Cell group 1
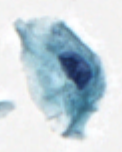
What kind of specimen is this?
Cervical cytology, Papanicolaou stain.
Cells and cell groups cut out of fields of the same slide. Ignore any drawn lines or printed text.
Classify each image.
Intermediate squamous cell(s). Category: normal cellular component.
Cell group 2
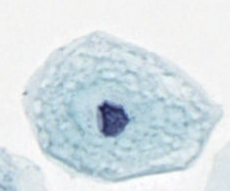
Seen here: intermediate squamous cell(s) (category: normal cellular component).
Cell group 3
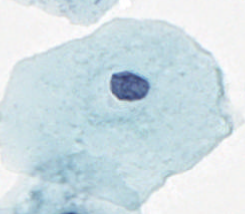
This shows intermediate squamous cell(s).
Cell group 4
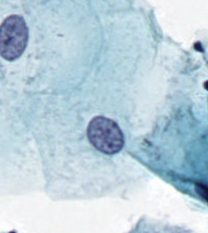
Read as intermediate squamous cell(s).
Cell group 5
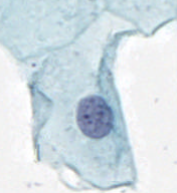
Read as intermediate squamous cell(s).
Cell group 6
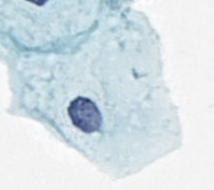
This shows intermediate squamous cell(s).